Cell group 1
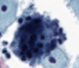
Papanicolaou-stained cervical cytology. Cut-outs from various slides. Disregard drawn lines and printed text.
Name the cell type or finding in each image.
This shows Gardnerella vaginalis.
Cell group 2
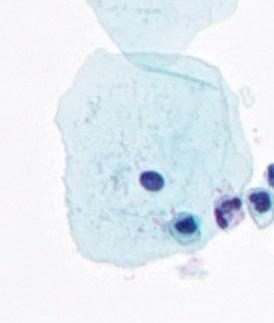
Read as superficial squamous cell(s).
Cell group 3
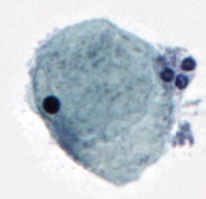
Superficial squamous cell(s). Category: normal cellular component.
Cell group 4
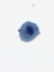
Seen here: parabasal cell(s) (category: normal cellular component).
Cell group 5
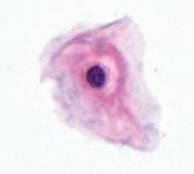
Superficial squamous cell(s).